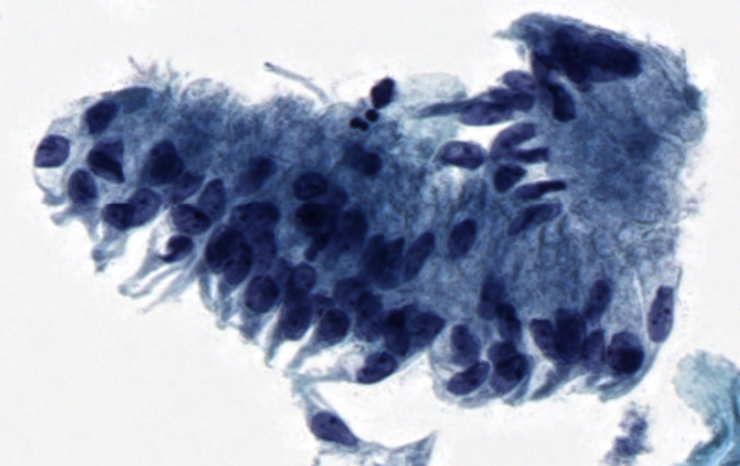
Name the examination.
Cervical Pap test under the microscope.
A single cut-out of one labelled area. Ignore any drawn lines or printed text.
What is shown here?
This shows endocervical cell(s).